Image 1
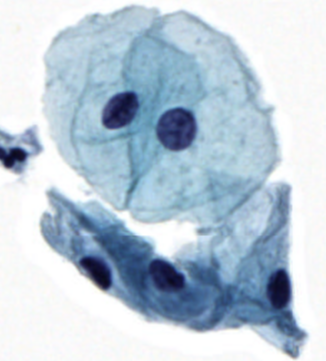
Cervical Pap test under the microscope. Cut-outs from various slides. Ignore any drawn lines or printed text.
{"finding": "intermediate squamous cell(s)", "category": "normal cellular component"}
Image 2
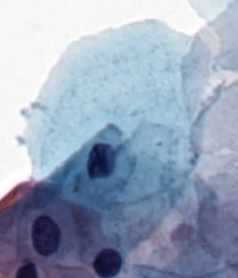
{"finding": "intermediate squamous cell(s)", "category": "normal cellular component"}
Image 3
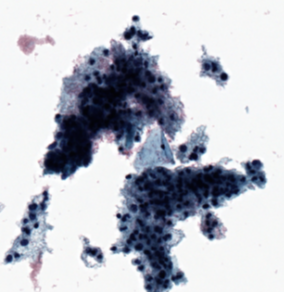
{"finding": "neutrophil(s)"}
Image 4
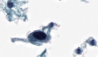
{"finding": "HSIL", "category": "epithelial cell abnormality, squamous"}